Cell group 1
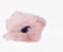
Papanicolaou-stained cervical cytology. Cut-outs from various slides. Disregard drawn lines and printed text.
The finding here is superficial squamous cell(s).
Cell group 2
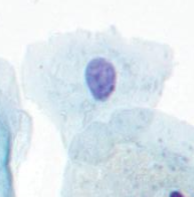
Interpretation: intermediate squamous cell(s).
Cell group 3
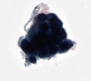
Atypical glandular cells, not otherwise specified (AGC-NOS).
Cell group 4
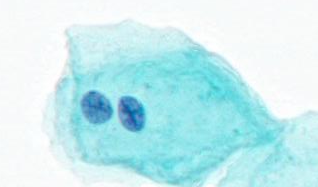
Interpretation: intermediate squamous cell(s).
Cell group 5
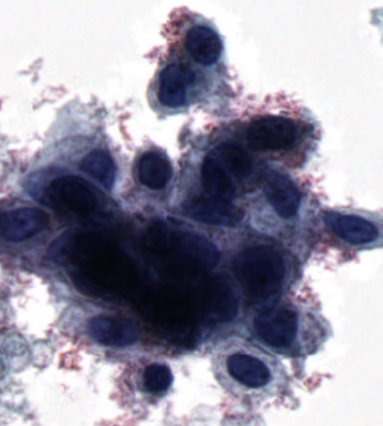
Squamous cell carcinoma. Category: epithelial cell abnormality, squamous.
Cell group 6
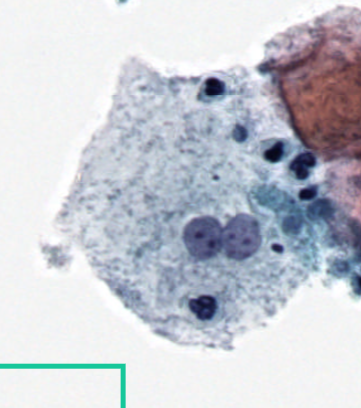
Interpretation: squamous cell(s) with repair.